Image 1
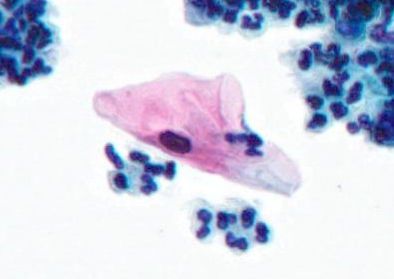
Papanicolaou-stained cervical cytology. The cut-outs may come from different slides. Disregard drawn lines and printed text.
Superficial squamous cell(s). Category: normal cellular component.
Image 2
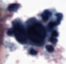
Read as cell(s) infected with herpes simplex virus (HSV).
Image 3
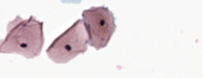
Superficial squamous cell(s).
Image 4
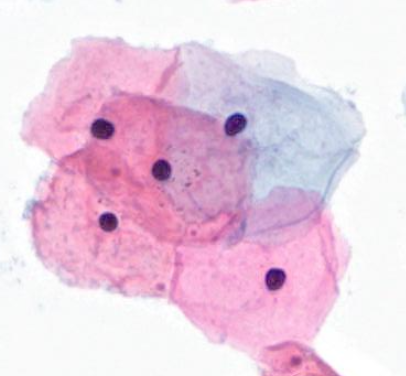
This shows superficial squamous cell(s).
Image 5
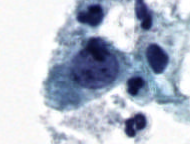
HSIL. Category: epithelial cell abnormality, squamous.